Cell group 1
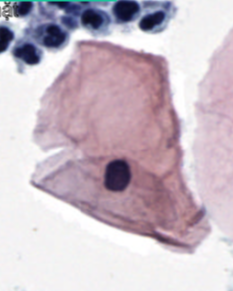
Papanicolaou-stained cervical cytology.
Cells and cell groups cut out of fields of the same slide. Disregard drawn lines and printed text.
The finding here is intermediate squamous cell(s).
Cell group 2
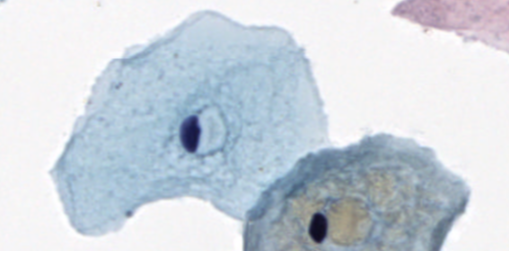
Seen here: superficial squamous cell(s) (category: normal cellular component).
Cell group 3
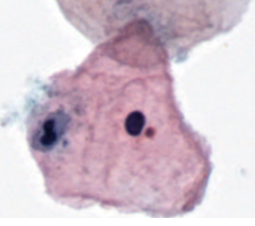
Read as superficial squamous cell(s).